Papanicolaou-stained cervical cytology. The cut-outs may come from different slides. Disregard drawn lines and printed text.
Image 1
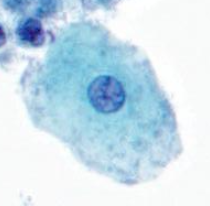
Interpretation: Gardnerella vaginalis.
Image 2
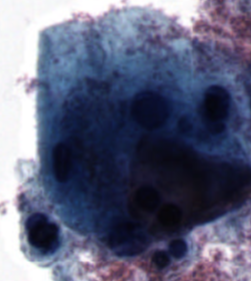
Seen here: Gardnerella vaginalis (category: organism).
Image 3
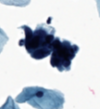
Adenocarcinoma in situ (AIS). Category: epithelial cell abnormality, glandular.
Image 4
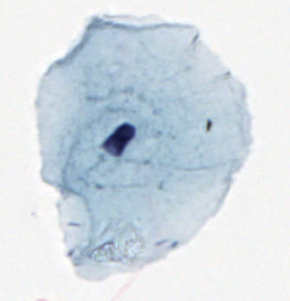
Read as superficial squamous cell(s).
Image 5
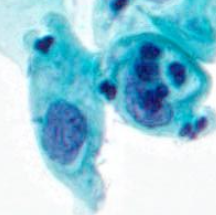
This shows atypical squamous cells, cannot exclude HSIL (ASC-H).